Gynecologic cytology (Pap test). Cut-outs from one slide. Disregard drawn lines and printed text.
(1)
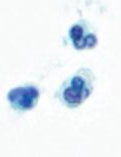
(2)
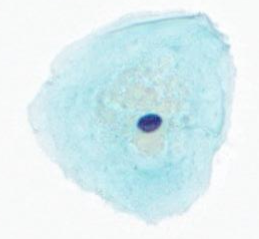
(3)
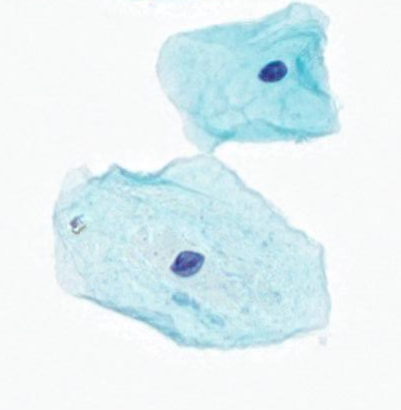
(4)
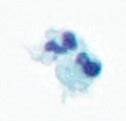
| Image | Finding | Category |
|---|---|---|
| 1 | polymorphonuclear neutrophil(s) | - |
| 2 | intermediate squamous cell(s) | normal cellular component |
| 3 | intermediate squamous cell(s) | normal cellular component |
| 4 | polymorphonuclear neutrophil(s) | - |